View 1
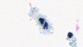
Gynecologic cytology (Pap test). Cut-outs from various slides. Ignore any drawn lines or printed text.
Interpretation: polymorphonuclear neutrophil(s).
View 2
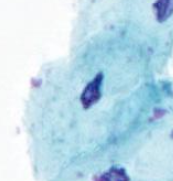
Interpretation: superficial squamous cell(s).